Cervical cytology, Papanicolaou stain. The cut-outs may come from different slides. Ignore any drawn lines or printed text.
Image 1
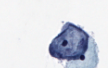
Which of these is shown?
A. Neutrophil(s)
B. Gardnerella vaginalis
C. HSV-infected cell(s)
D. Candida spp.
B. Gardnerella vaginalis
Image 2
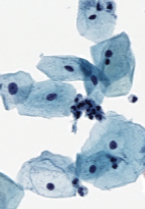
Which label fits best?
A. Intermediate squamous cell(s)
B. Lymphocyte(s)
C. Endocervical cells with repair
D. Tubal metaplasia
A. Intermediate squamous cell(s)